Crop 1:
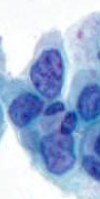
Pap test, light microscopy.
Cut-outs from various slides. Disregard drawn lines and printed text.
High-grade squamous intraepithelial lesion (HSIL).
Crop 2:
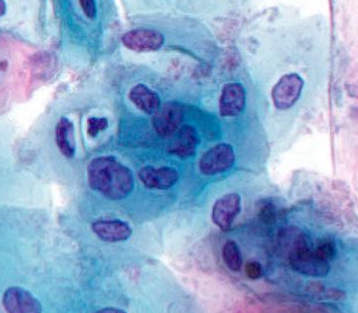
Seen here: low-grade squamous intraepithelial lesion (LSIL) (category: epithelial cell abnormality, squamous).